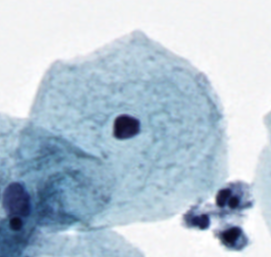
Pap test, light microscopy.
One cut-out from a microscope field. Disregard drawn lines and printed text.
Superficial squamous cell(s).